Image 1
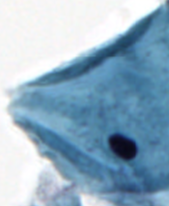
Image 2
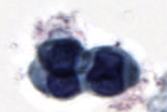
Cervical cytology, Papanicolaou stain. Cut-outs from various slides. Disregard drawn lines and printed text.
Image 1: superficial squamous cell(s)
Image 2: adenocarcinoma, NOS